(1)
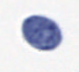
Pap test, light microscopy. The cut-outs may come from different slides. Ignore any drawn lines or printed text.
Read as lymphocyte(s).
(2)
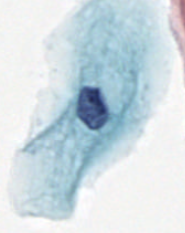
Intermediate squamous cell(s).
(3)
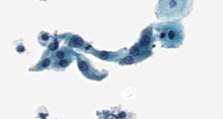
Read as squamous metaplasia.
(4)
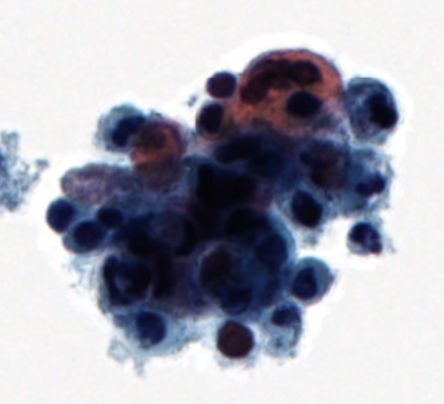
HSIL.
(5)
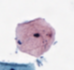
Seen here: superficial squamous cell(s) (category: normal cellular component).
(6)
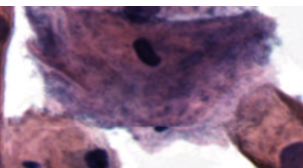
Superficial squamous cell(s). Category: normal cellular component.